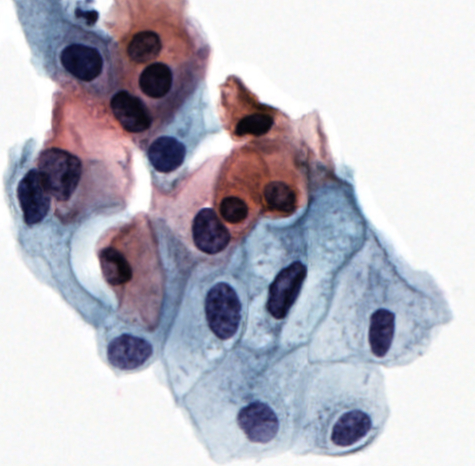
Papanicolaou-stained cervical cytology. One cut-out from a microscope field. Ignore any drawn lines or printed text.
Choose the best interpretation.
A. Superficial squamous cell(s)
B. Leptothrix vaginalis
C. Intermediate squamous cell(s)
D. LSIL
D. LSIL